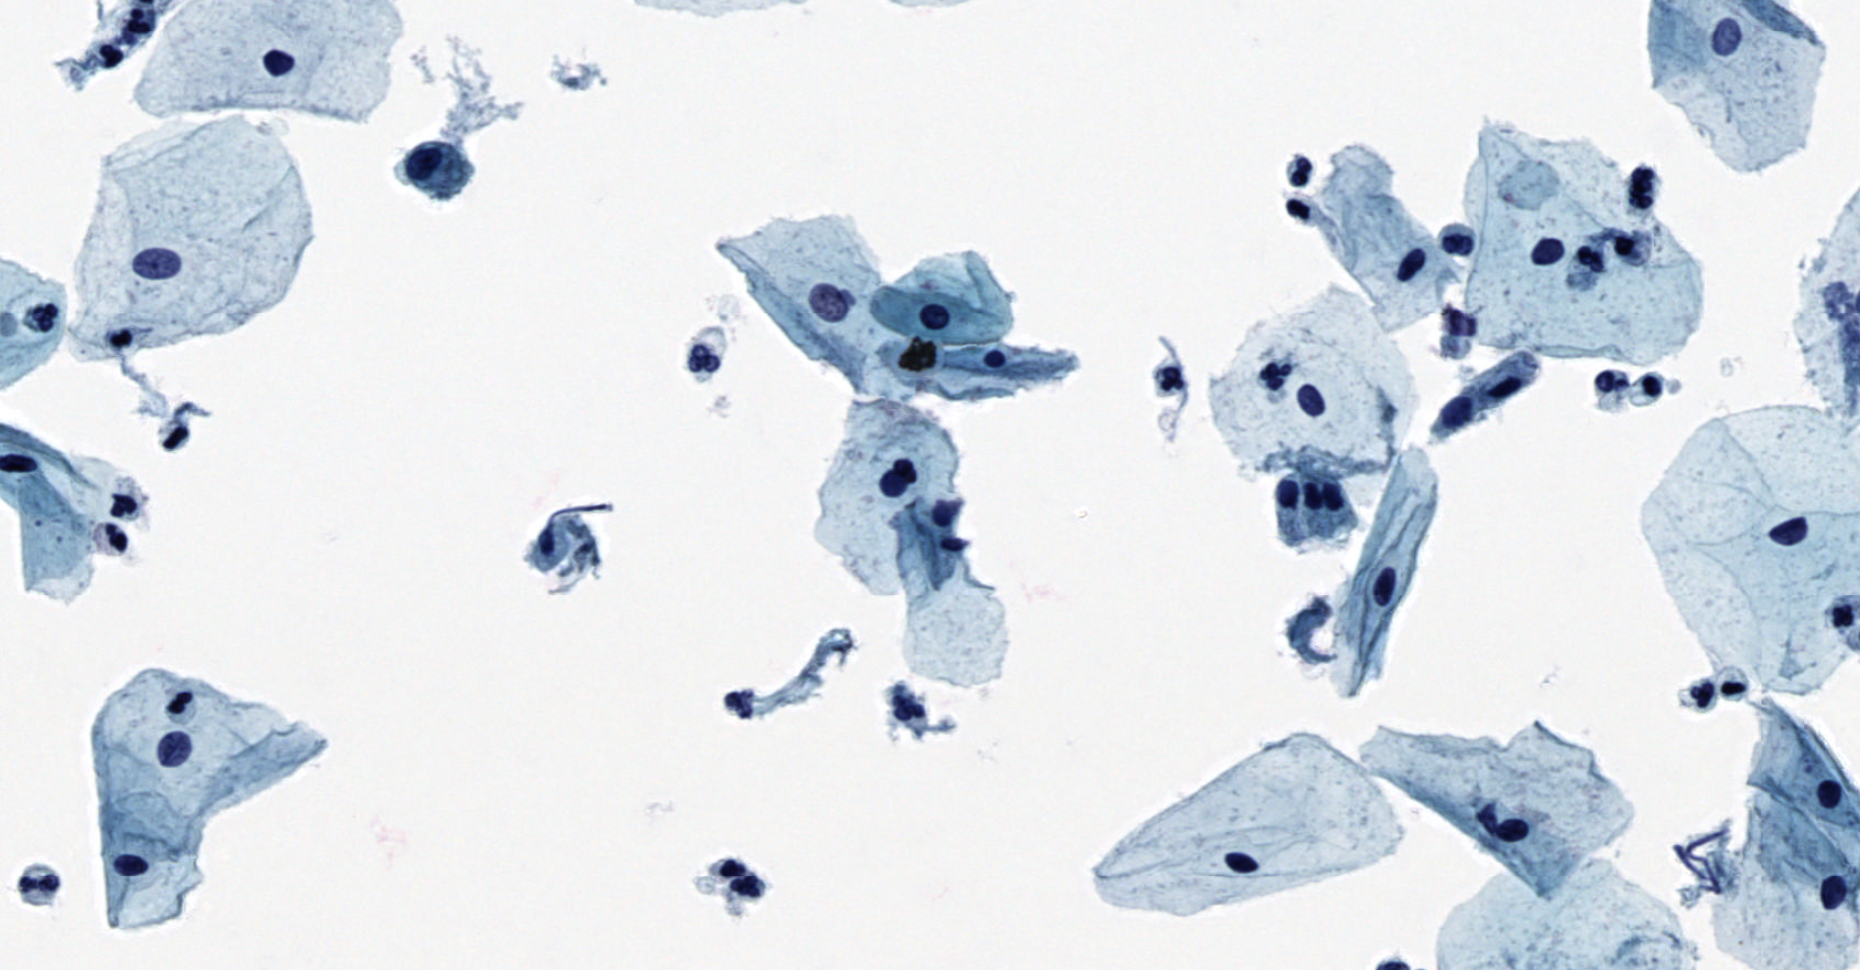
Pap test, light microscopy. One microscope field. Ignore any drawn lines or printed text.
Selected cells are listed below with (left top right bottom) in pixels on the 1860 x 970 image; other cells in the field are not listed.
1. Intermediate squamous cell(s): (0 45 343 438)
2. Intermediate squamous cell(s): (74 648 402 967)
3. Intermediate squamous cell(s): (677 141 1115 674)
4. Superficial squamous cell(s): (1056 740 1438 936)
5. Intermediate squamous cell(s): (1622 0 1860 219)